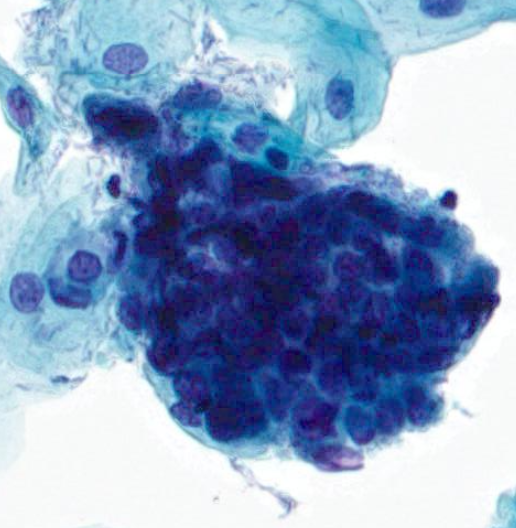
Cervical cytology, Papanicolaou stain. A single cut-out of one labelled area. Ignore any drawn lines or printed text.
Read as endocervical cell(s).